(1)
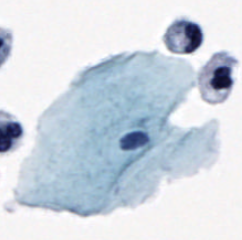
Pap test, light microscopy.
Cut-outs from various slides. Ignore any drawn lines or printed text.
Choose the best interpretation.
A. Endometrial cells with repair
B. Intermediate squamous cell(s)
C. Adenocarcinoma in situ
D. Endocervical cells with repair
B. Intermediate squamous cell(s)
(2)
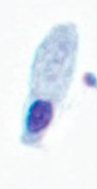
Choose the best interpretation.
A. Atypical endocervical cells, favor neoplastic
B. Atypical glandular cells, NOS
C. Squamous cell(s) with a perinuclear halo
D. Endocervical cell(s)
D. Endocervical cell(s)
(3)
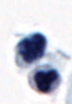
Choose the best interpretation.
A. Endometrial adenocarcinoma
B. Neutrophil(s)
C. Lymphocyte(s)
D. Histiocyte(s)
B. Neutrophil(s)